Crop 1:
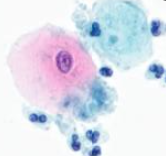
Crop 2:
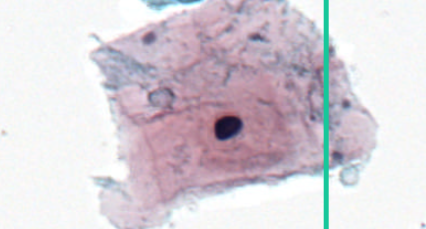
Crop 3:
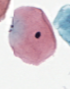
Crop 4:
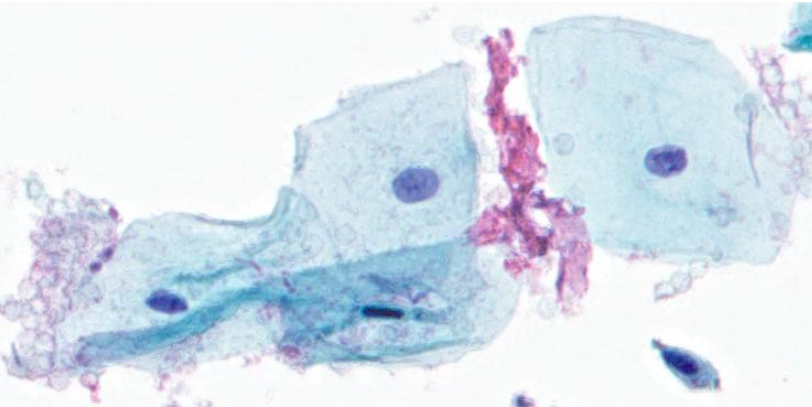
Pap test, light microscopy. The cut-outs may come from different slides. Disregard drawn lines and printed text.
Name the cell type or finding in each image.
Crop 1: superficial squamous cell(s)
Crop 2: superficial squamous cell(s)
Crop 3: superficial squamous cell(s)
Crop 4: intermediate squamous cell(s)